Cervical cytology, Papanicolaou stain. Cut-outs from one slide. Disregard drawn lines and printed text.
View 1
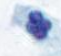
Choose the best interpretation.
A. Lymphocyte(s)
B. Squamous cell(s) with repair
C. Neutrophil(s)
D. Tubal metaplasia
C. Neutrophil(s)
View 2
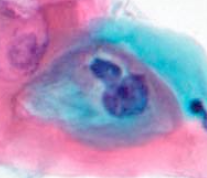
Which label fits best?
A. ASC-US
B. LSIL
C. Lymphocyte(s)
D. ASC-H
B. LSIL
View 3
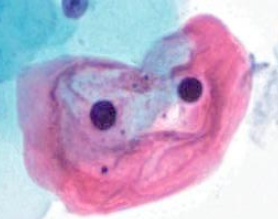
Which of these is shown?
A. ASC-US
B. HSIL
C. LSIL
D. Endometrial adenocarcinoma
A. ASC-US